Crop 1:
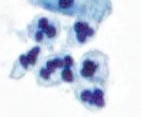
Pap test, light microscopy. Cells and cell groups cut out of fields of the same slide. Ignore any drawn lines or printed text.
Neutrophil(s).
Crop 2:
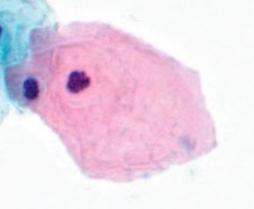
This shows superficial squamous cell(s).
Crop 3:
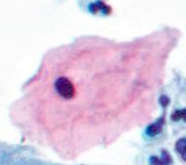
Interpretation: superficial squamous cell(s).
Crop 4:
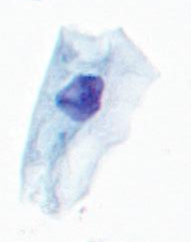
This shows atypical squamous cells of undetermined significance (ASC-US).
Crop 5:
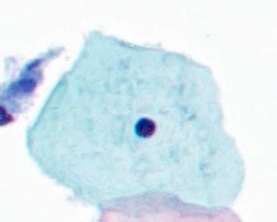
The finding here is intermediate squamous cell(s).